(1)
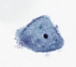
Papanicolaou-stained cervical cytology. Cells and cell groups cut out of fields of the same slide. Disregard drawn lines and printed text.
{"finding": "Gardnerella vaginalis", "category": "organism"}
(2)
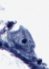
{"finding": "Gardnerella vaginalis", "category": "organism"}
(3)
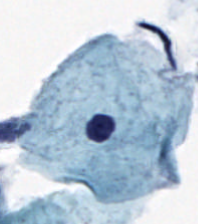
{"finding": "intermediate squamous cell(s)", "category": "normal cellular component"}
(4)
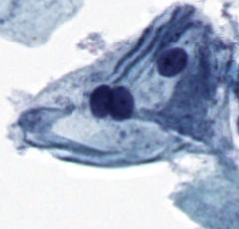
{"finding": "intermediate squamous cell(s)", "category": "normal cellular component"}
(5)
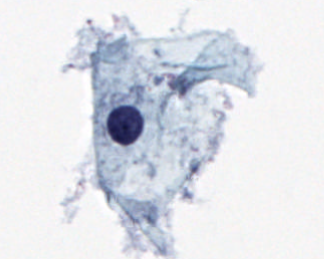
{"finding": "intermediate squamous cell(s)", "category": "normal cellular component"}
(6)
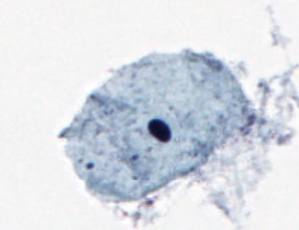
{"finding": "Gardnerella vaginalis", "category": "organism"}
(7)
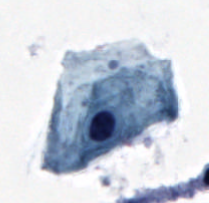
{"finding": "Gardnerella vaginalis", "category": "organism"}
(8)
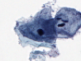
{"finding": "Gardnerella vaginalis", "category": "organism"}